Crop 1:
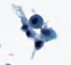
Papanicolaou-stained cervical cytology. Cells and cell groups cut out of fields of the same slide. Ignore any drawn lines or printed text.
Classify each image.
Seen here: parabasal cell(s) (category: normal cellular component).
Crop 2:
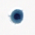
Parabasal cell(s). Category: normal cellular component.
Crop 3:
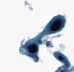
The finding here is squamous metaplasia.
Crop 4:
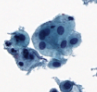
Parabasal cell(s). Category: normal cellular component.
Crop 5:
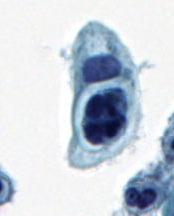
Interpretation: HSIL.
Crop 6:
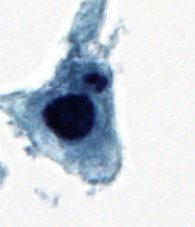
Read as LSIL.